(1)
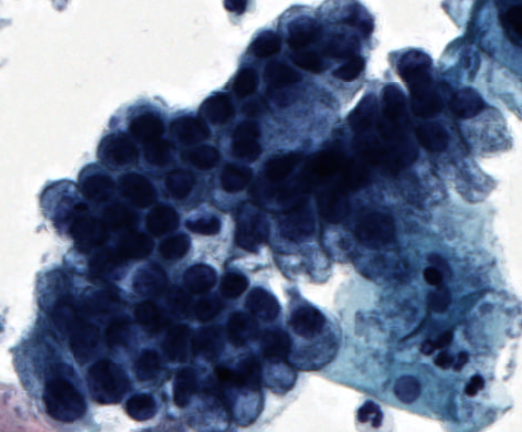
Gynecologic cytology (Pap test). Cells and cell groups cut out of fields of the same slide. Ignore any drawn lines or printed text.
The finding here is endocervical cell(s).
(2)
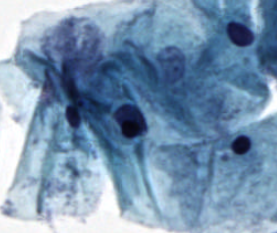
Read as intermediate squamous cell(s).
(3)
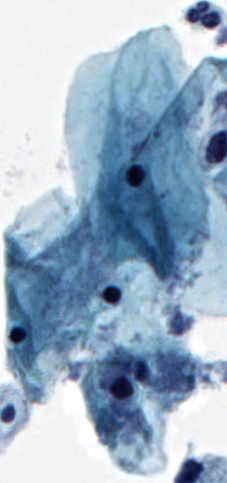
The finding here is intermediate squamous cell(s).
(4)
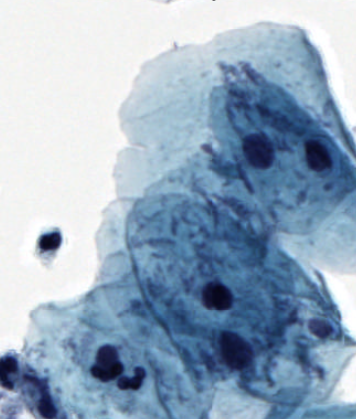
Intermediate squamous cell(s). Category: normal cellular component.
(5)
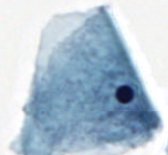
Superficial squamous cell(s). Category: normal cellular component.
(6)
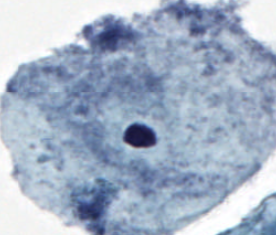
Gardnerella vaginalis. Category: organism.
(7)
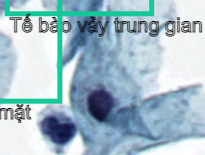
Interpretation: intermediate squamous cell(s).
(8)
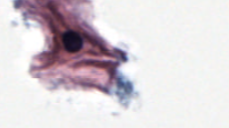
Read as superficial squamous cell(s).